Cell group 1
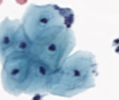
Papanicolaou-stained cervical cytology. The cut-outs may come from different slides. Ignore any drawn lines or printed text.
Intermediate squamous cell(s).
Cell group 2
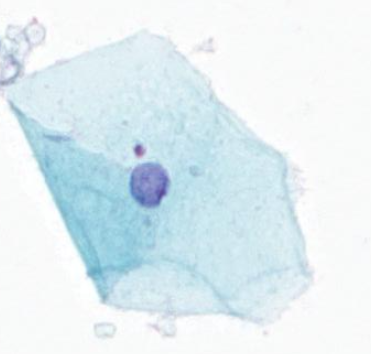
Interpretation: intermediate squamous cell(s).
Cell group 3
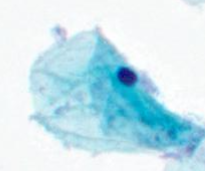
Superficial squamous cell(s).
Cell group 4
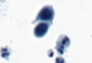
Read as high-grade squamous intraepithelial lesion (HSIL).
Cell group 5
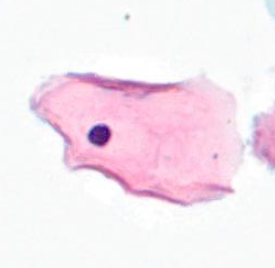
Superficial squamous cell(s). Category: normal cellular component.
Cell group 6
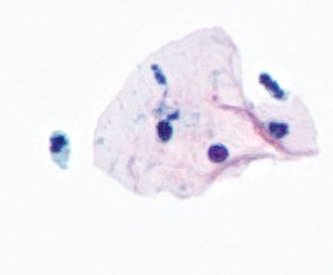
Superficial squamous cell(s).